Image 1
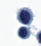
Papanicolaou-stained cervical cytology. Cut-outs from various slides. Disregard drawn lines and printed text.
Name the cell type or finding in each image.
High-grade squamous intraepithelial lesion (HSIL). Category: epithelial cell abnormality, squamous.
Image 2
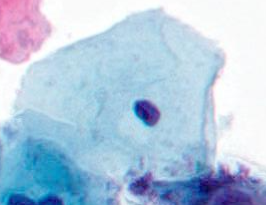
Superficial squamous cell(s). Category: normal cellular component.
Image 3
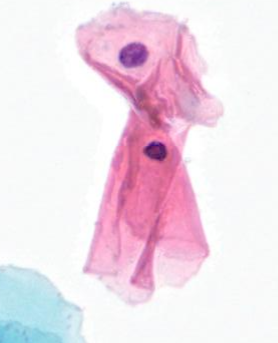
The finding here is superficial squamous cell(s).
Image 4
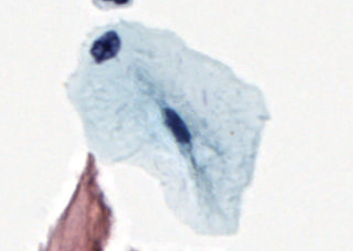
Seen here: superficial squamous cell(s) (category: normal cellular component).
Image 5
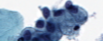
This shows endocervical cell(s).
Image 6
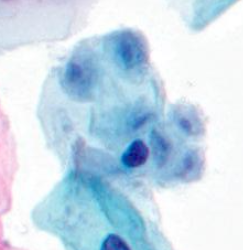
Seen here: Trichomonas vaginalis (category: organism).
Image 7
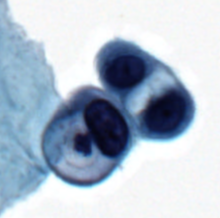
Interpretation: atypical glandular cells, favor neoplastic (AGC-FN).
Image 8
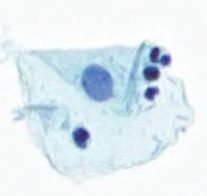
The finding here is intermediate squamous cell(s).